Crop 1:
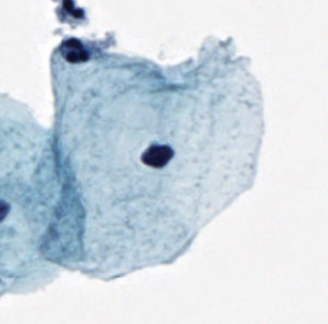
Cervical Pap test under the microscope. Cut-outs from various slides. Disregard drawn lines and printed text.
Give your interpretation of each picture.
Superficial squamous cell(s). Category: normal cellular component.
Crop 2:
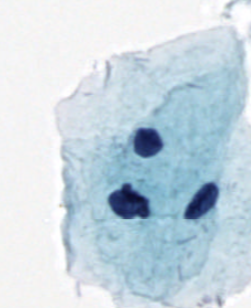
Intermediate squamous cell(s).
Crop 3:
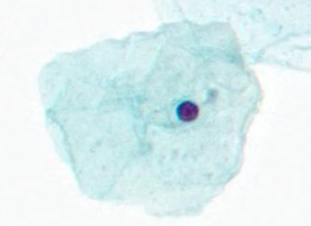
Interpretation: superficial squamous cell(s).